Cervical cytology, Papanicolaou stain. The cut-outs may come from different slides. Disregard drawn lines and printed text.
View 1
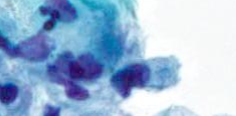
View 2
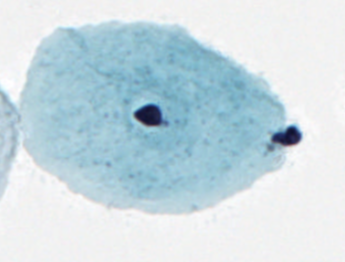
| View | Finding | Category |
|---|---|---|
| 1 | endocervical cell(s) | normal cellular component |
| 2 | superficial squamous cell(s) | normal cellular component |